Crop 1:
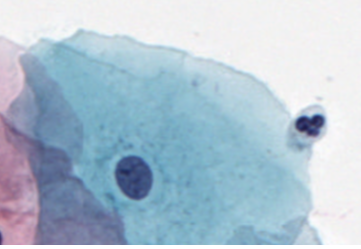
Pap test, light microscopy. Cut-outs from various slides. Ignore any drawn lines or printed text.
Read as intermediate squamous cell(s).
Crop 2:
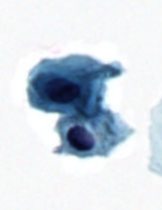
ASC-US. Category: epithelial cell abnormality, squamous.
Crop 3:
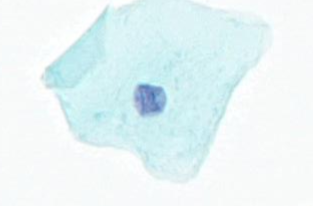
Intermediate squamous cell(s).
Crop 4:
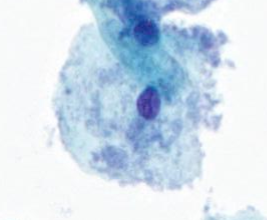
This shows Gardnerella vaginalis (shift in flora suggestive of bacterial vaginosis).
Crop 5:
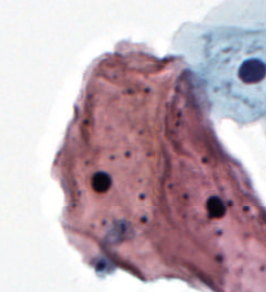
Read as superficial squamous cell(s).